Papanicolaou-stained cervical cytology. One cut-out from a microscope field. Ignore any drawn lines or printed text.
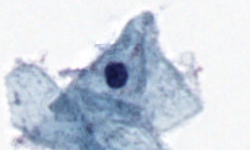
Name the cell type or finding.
Shift in flora suggestive of bacterial vaginosis. Category: organism.